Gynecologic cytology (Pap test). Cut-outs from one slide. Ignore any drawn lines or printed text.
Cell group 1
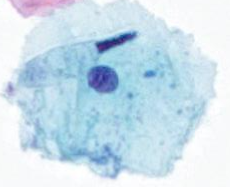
Finding: intermediate squamous cell(s)
Category: normal cellular component
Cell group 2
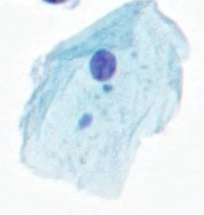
Finding: intermediate squamous cell(s)
Category: normal cellular component
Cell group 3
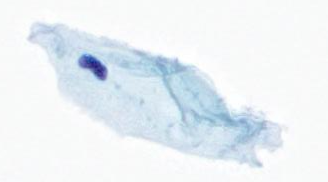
Finding: superficial squamous cell(s)
Category: normal cellular component
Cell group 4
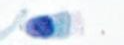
Finding: endocervical glandular cell(s)
Category: normal cellular component
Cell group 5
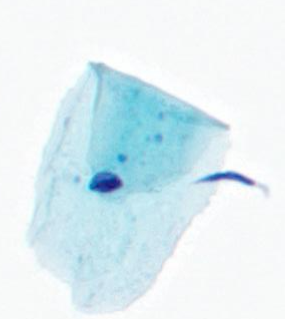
Finding: intermediate squamous cell(s)
Category: normal cellular component
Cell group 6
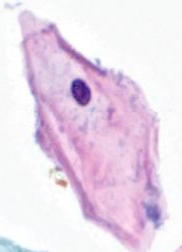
Finding: superficial squamous cell(s)
Category: normal cellular component
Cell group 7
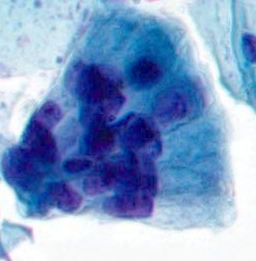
Finding: endocervical glandular cell(s)
Category: normal cellular component
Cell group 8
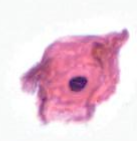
Finding: superficial squamous cell(s)
Category: normal cellular component